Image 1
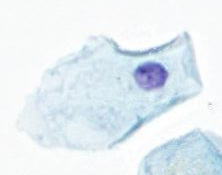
Papanicolaou-stained cervical cytology.
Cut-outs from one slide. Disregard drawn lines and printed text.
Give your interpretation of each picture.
Read as intermediate squamous cell(s).
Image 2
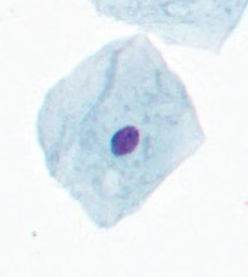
Seen here: intermediate squamous cell(s) (category: normal cellular component).
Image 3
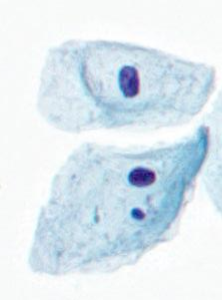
Intermediate squamous cell(s). Category: normal cellular component.
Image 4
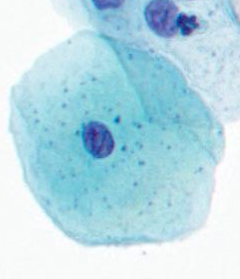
Intermediate squamous cell(s). Category: normal cellular component.
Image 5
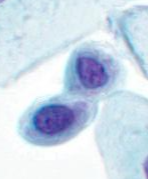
Interpretation: ASC-H.
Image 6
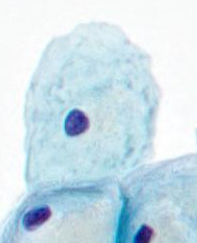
Intermediate squamous cell(s).